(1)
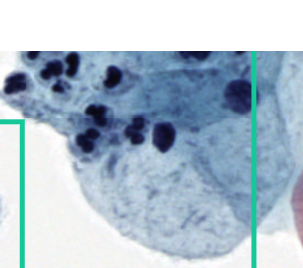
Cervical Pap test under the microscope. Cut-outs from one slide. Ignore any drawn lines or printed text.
{"finding": "intermediate squamous cell(s)", "category": "normal cellular component"}
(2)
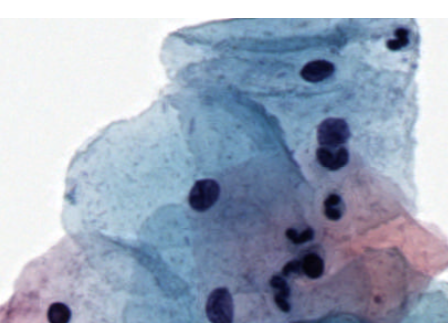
{"finding": "intermediate squamous cell(s)", "category": "normal cellular component"}